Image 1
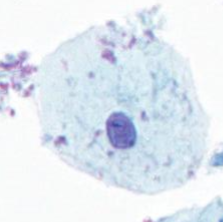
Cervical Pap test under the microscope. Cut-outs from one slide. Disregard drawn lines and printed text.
Intermediate squamous cell(s).
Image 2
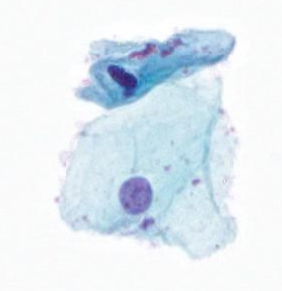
Seen here: intermediate squamous cell(s) (category: normal cellular component).
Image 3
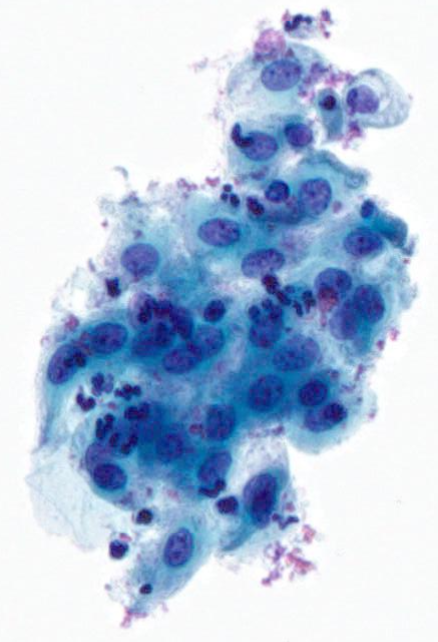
Seen here: parabasal cell(s) (category: normal cellular component).
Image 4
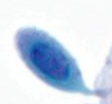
The finding here is parabasal cell(s).
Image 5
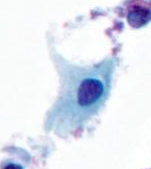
Interpretation: squamous metaplasia.